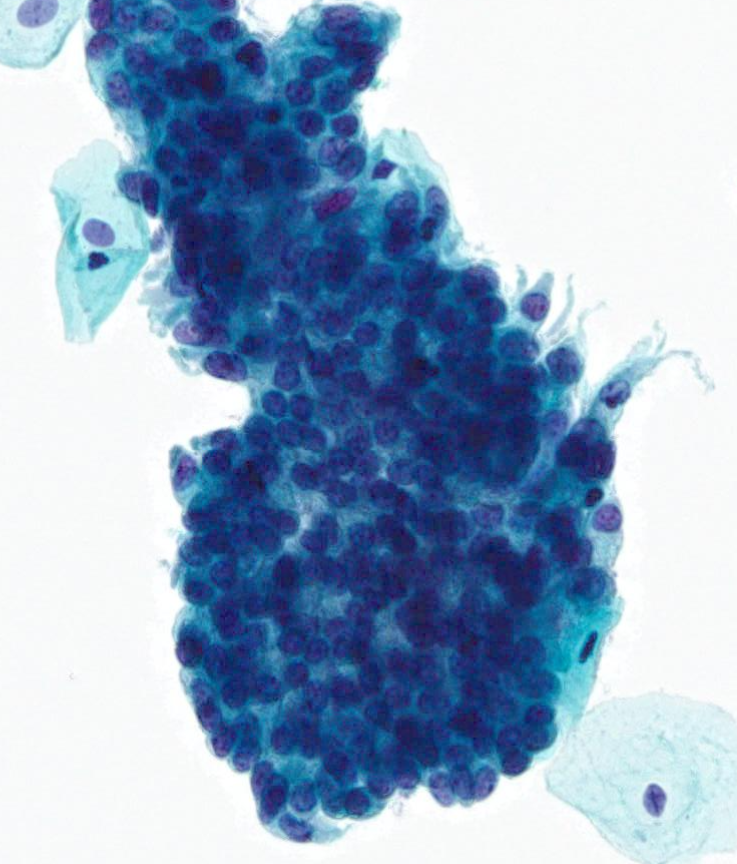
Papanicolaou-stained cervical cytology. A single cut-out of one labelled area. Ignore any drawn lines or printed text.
Finding: endometrial cells